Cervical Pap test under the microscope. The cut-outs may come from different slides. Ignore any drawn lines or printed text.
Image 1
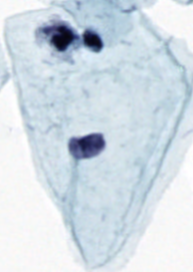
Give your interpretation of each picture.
Intermediate squamous cell(s). Category: normal cellular component.
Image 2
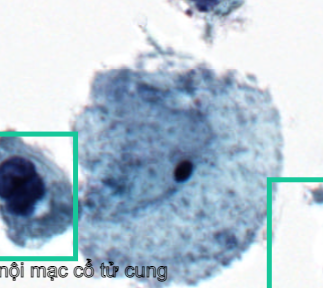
Gardnerella vaginalis (shift in flora suggestive of bacterial vaginosis). Category: organism.
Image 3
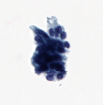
Seen here: high-grade squamous intraepithelial lesion (HSIL) (category: epithelial cell abnormality, squamous).
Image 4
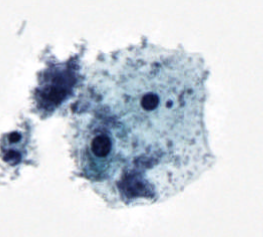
Superficial squamous cell(s).
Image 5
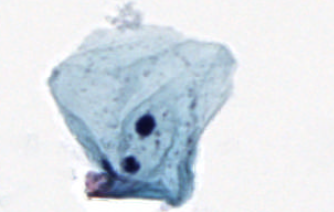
Superficial squamous cell(s).